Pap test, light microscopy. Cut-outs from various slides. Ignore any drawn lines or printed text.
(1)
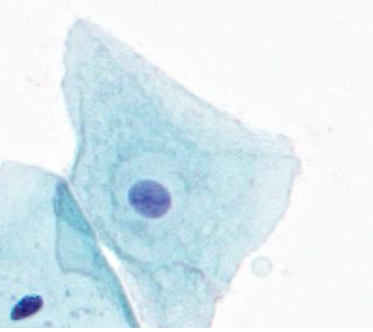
Finding: intermediate squamous cell(s)
Category: normal cellular component
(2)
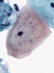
Finding: superficial squamous cell(s)
Category: normal cellular component
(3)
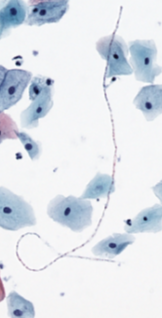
Finding: fungal organisms morphologically consistent with Candida spp.
Category: organism
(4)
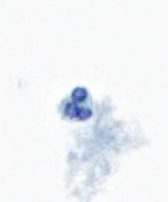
Finding: polymorphonuclear neutrophil(s)
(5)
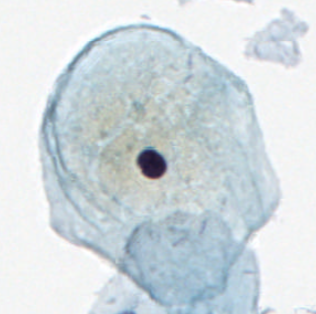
Finding: superficial squamous cell(s)
Category: normal cellular component
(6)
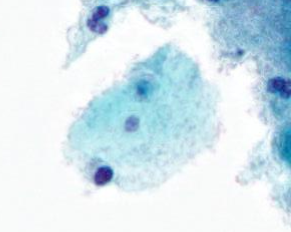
Finding: Gardnerella vaginalis (shift in flora suggestive of bacterial vaginosis)
Category: organism
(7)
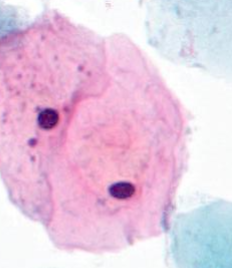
Finding: superficial squamous cell(s)
Category: normal cellular component
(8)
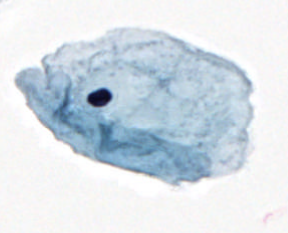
Finding: superficial squamous cell(s)
Category: normal cellular component